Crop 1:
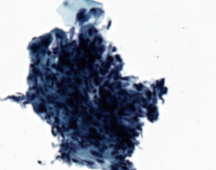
Cervical cytology, Papanicolaou stain.
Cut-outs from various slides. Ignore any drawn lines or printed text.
Read as parabasal cell(s).
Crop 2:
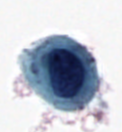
Basal cell(s). Category: normal cellular component.
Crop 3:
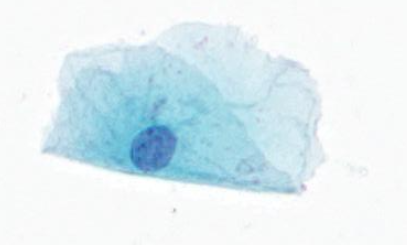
Intermediate squamous cell(s).
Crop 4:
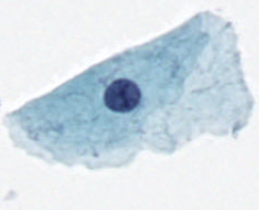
Intermediate squamous cell(s). Category: normal cellular component.
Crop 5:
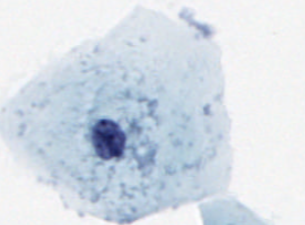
Seen here: intermediate squamous cell(s) (category: normal cellular component).